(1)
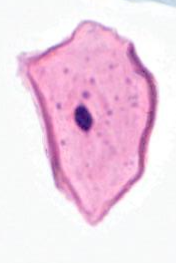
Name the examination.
Cervical cytology, Papanicolaou stain.
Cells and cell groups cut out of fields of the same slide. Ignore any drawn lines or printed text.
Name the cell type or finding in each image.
Interpretation: superficial squamous cell(s).
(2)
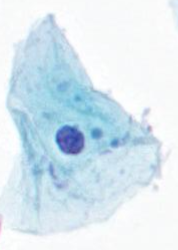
The finding here is intermediate squamous cell(s).
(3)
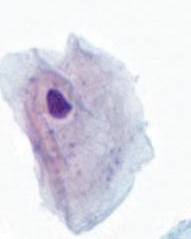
Seen here: intermediate squamous cell(s) (category: normal cellular component).
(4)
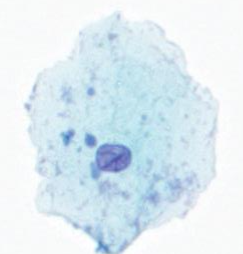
Read as intermediate squamous cell(s).
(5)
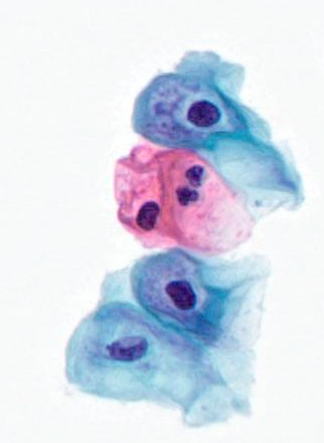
Seen here: ASC-US (category: epithelial cell abnormality, squamous).